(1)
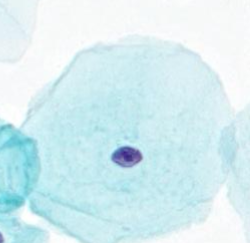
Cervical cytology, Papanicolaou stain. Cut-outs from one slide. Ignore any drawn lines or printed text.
Finding: intermediate squamous cell(s)
Category: normal cellular component
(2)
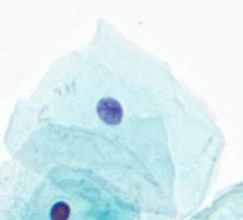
Finding: intermediate squamous cell(s)
Category: normal cellular component
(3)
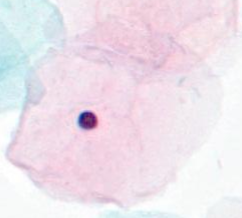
Finding: superficial squamous cell(s)
Category: normal cellular component
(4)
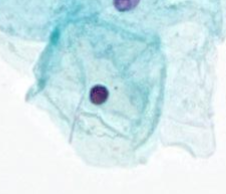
Finding: superficial squamous cell(s)
Category: normal cellular component
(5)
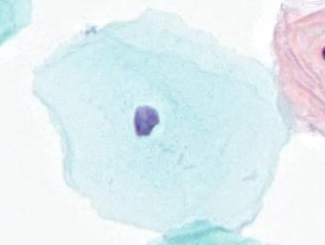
Finding: intermediate squamous cell(s)
Category: normal cellular component
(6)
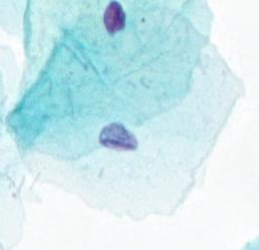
Finding: intermediate squamous cell(s)
Category: normal cellular component
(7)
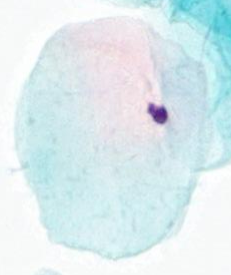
Finding: superficial squamous cell(s)
Category: normal cellular component
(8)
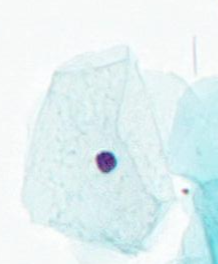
Finding: superficial squamous cell(s)
Category: normal cellular component